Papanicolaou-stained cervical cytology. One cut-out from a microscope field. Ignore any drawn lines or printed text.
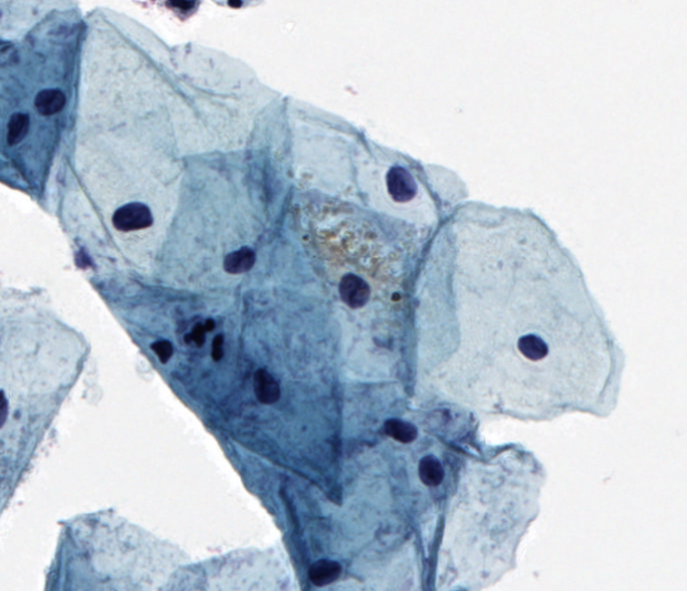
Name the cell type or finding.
Seen here: intermediate squamous cell(s) (category: normal cellular component).